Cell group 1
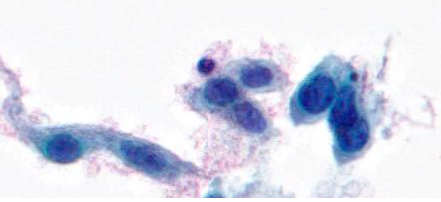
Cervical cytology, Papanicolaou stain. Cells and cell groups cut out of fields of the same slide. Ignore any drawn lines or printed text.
HSIL.
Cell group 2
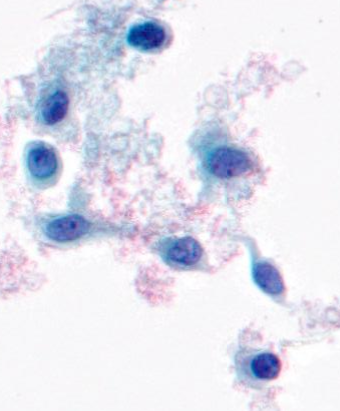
HSIL. Category: epithelial cell abnormality, squamous.
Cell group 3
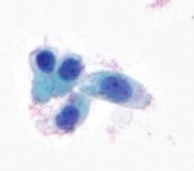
The finding here is HSIL.
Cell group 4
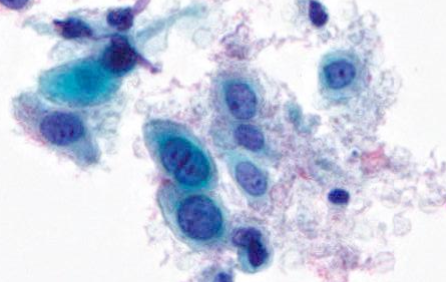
This shows HSIL.
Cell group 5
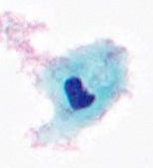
Read as LSIL.